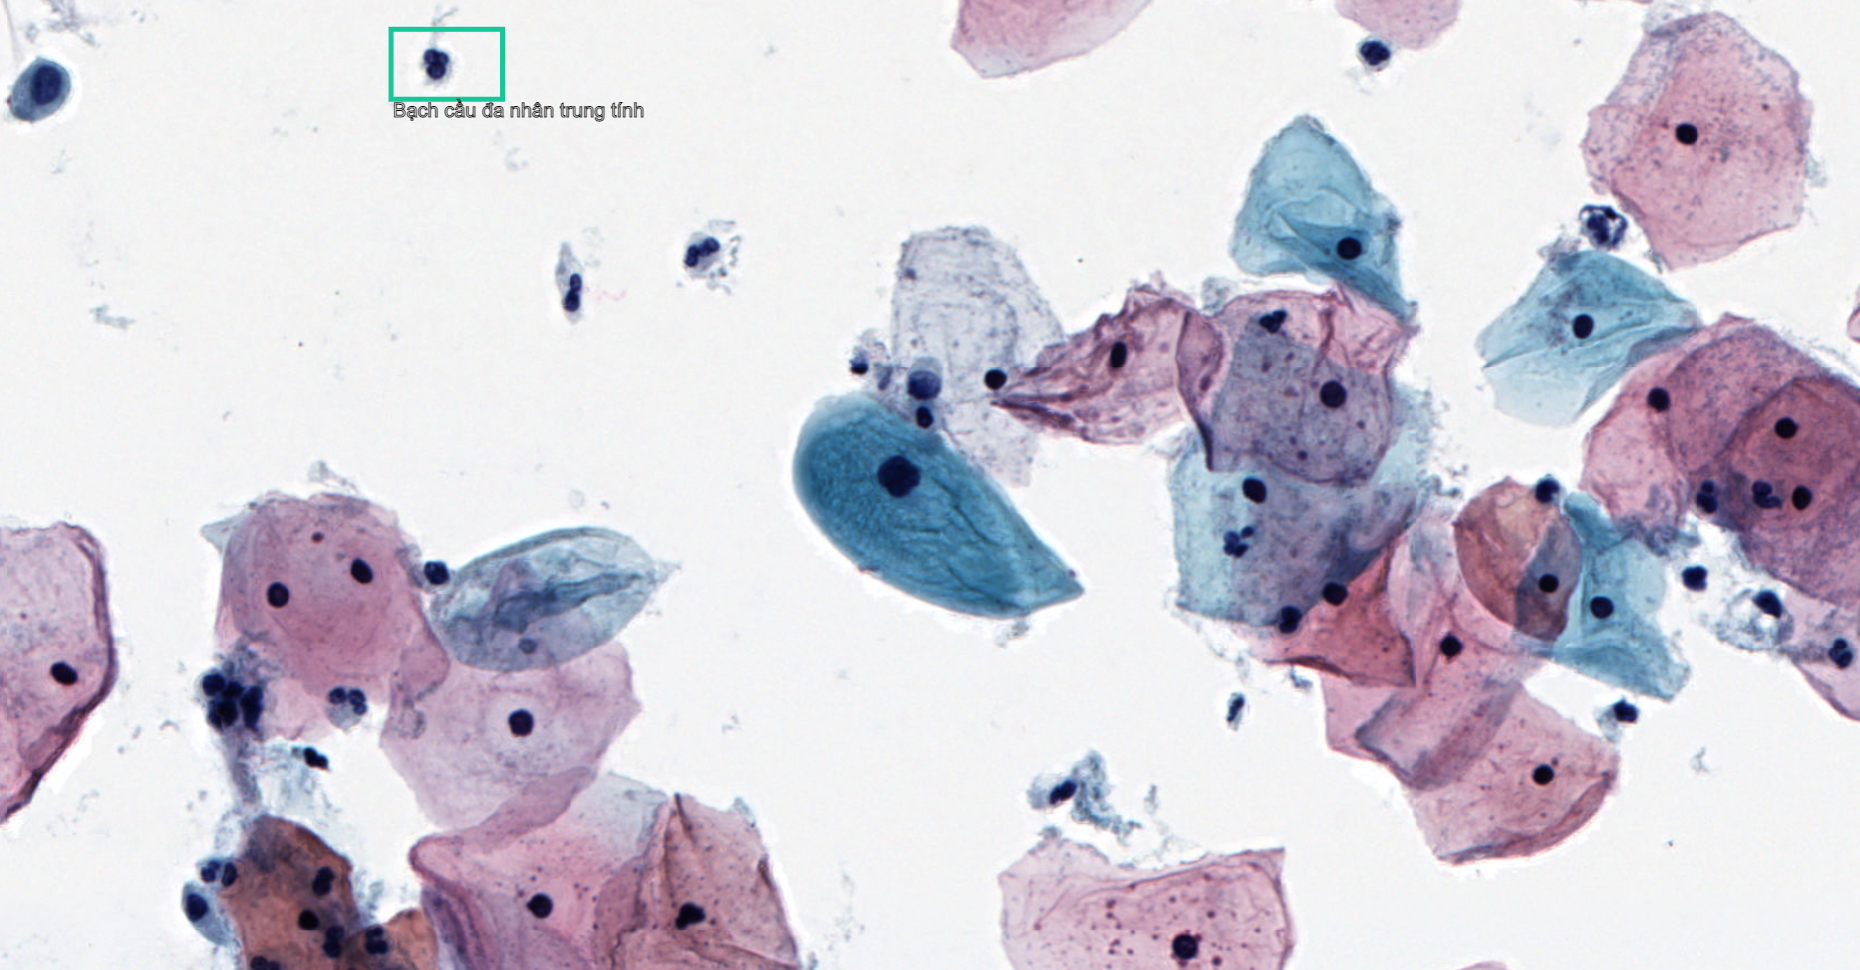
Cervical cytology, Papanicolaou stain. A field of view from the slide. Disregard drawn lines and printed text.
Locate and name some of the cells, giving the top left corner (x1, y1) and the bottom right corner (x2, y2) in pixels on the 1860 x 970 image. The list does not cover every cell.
Superficial squamous cell(s) at x1=0, y1=482, x2=155, y2=849
Neutrophil(s) at x1=192, y1=829, x2=266, y2=901
Neutrophil(s) at x1=304, y1=652, x2=391, y2=753
Neutrophil(s) at x1=350, y1=923, x2=404, y2=967
Neutrophil(s) at x1=391, y1=29, x2=503, y2=99
Superficial squamous cell(s) at x1=400, y1=775, x2=824, y2=970
Neutrophil(s) at x1=494, y1=156, x2=765, y2=324
Superficial squamous cell(s) at x1=898, y1=45, x2=1449, y2=495
Neutrophil(s) at x1=1213, y1=515, x2=1296, y2=604
Neutrophil(s) at x1=1340, y1=21, x2=1423, y2=82
Superficial squamous cell(s) at x1=1576, y1=1, x2=1827, y2=281
Neutrophil(s) at x1=1582, y1=668, x2=1685, y2=777
Neutrophil(s) at x1=1650, y1=447, x2=1783, y2=613
Neutrophil(s) at x1=1801, y1=608, x2=1860, y2=711